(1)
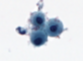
Papanicolaou-stained cervical cytology.
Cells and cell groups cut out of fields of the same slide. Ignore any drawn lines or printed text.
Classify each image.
The finding here is parabasal cell(s).
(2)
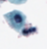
Read as parabasal cell(s).
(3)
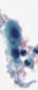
Seen here: squamous metaplasia (category: non-neoplastic finding).
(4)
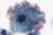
Interpretation: intermediate squamous cell(s).